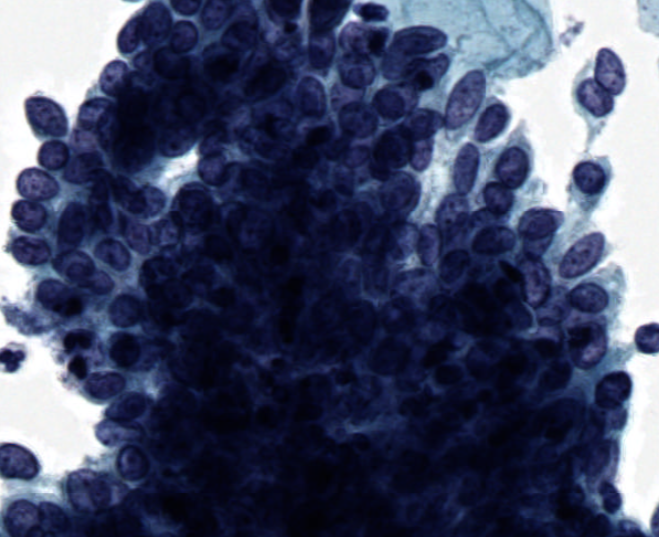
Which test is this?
Gynecologic cytology (Pap test).
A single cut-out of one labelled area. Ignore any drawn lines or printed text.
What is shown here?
Read as atypical glandular cells, not otherwise specified (AGC-NOS).